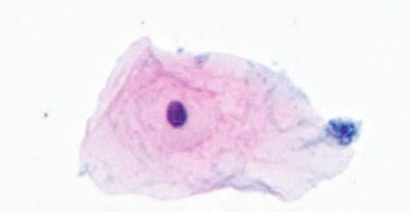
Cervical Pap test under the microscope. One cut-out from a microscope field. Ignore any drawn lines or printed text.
{"finding": "superficial squamous cell(s)", "category": "normal cellular component"}